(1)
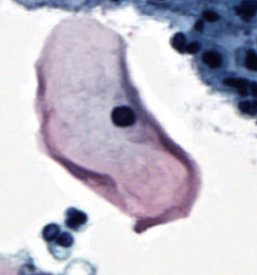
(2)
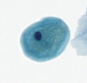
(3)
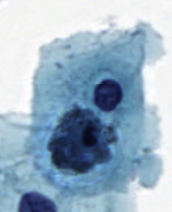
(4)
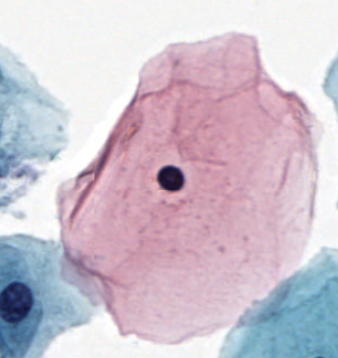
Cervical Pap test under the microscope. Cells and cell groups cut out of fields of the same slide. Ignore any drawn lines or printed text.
Image 1: superficial squamous cell(s)
Image 2: squamous metaplasia
Image 3: intermediate squamous cell(s)
Image 4: superficial squamous cell(s)